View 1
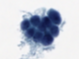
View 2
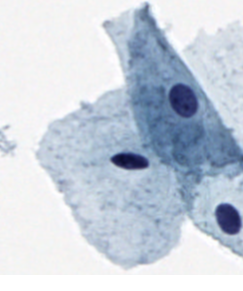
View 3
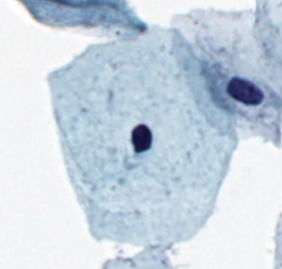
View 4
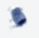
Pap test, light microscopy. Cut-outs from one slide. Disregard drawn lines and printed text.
View 1: endometrial cells
View 2: superficial squamous cell(s)
View 3: superficial squamous cell(s)
View 4: endocervical glandular cell(s)